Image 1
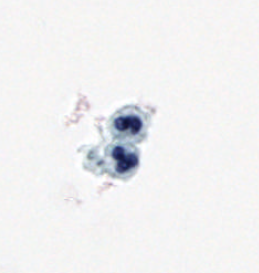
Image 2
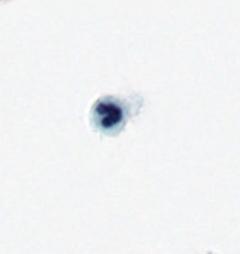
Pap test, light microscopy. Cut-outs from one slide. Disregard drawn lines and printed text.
Image 1: neutrophil(s)
Image 2: neutrophil(s)